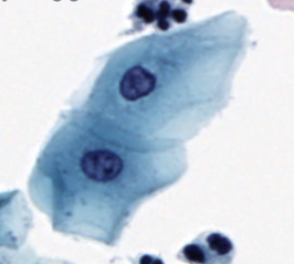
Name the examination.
Pap test, light microscopy.
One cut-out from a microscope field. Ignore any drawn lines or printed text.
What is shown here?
The finding here is intermediate squamous cell(s).